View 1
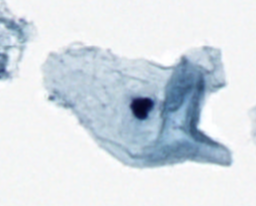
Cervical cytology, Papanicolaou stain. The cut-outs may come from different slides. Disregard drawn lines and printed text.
Seen here: superficial squamous cell(s) (category: normal cellular component).
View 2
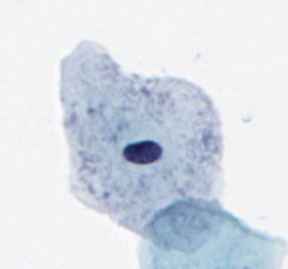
Intermediate squamous cell(s).
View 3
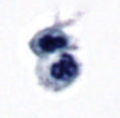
Neutrophil(s).
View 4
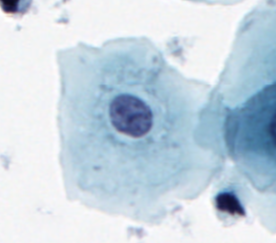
The finding here is intermediate squamous cell(s).
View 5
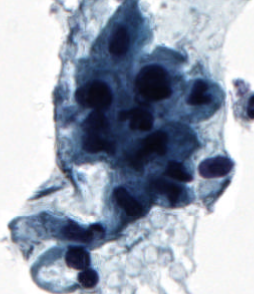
Interpretation: LSIL.
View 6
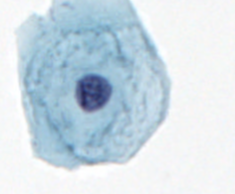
Intermediate squamous cell(s).